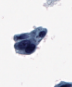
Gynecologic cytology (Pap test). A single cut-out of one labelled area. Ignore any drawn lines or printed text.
Finding: atypical endometrial cells, NOS
Category: epithelial cell abnormality, glandular